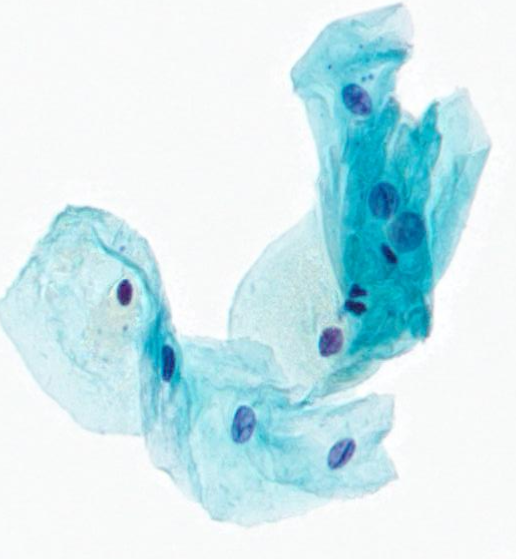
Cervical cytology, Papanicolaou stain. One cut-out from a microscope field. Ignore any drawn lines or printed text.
Finding: intermediate squamous cell(s)
Category: normal cellular component